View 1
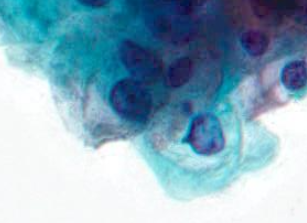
Cervical cytology, Papanicolaou stain.
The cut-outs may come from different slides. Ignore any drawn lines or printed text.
Interpretation: low-grade squamous intraepithelial lesion (LSIL).
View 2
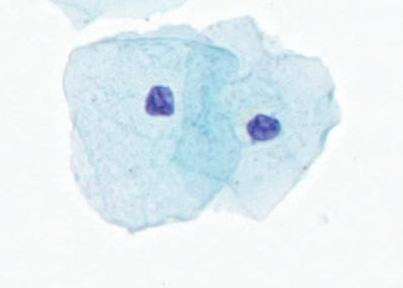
Seen here: intermediate squamous cell(s) (category: normal cellular component).
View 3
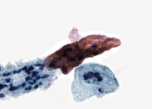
Read as keratotic change.
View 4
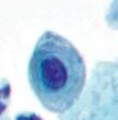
The finding here is squamous metaplasia.